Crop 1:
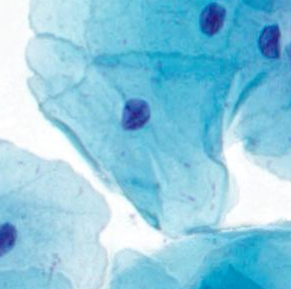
Pap test, light microscopy.
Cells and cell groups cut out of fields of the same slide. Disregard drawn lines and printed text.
{"finding": "intermediate squamous cell(s)", "category": "normal cellular component"}
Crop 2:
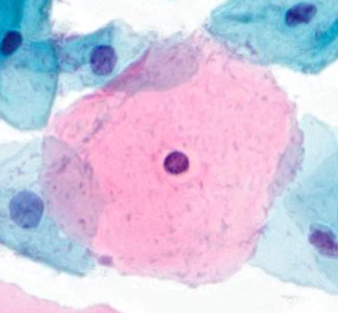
{"finding": "superficial squamous cell(s)", "category": "normal cellular component"}
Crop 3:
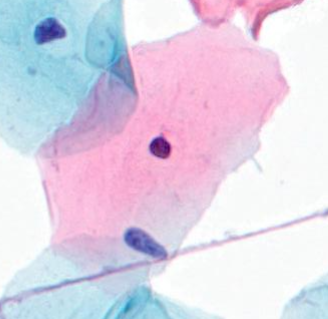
{"finding": "superficial squamous cell(s)", "category": "normal cellular component"}
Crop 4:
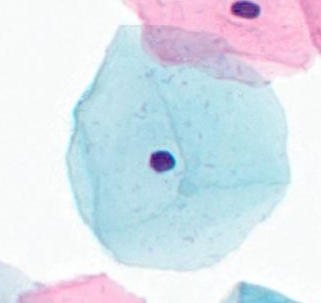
{"finding": "superficial squamous cell(s)", "category": "normal cellular component"}
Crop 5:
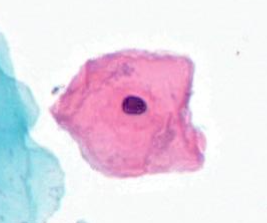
{"finding": "superficial squamous cell(s)", "category": "normal cellular component"}
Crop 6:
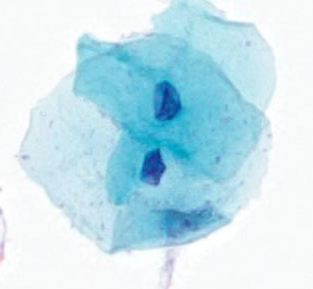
{"finding": "intermediate squamous cell(s)", "category": "normal cellular component"}